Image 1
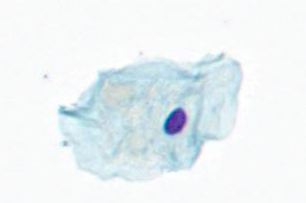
Pap test, light microscopy.
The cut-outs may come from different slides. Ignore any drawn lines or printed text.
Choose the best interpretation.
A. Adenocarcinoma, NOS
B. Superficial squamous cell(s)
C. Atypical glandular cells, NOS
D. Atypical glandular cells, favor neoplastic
B. Superficial squamous cell(s)
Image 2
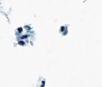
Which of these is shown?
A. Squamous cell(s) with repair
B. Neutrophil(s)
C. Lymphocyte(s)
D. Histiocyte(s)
B. Neutrophil(s)
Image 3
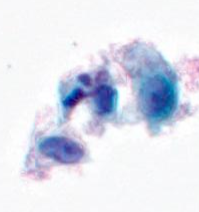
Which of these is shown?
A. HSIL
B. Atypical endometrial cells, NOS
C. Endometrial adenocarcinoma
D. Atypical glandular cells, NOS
A. HSIL